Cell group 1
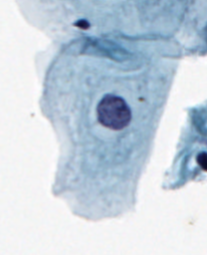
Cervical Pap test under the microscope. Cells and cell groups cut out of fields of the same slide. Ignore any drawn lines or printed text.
The finding here is intermediate squamous cell(s).
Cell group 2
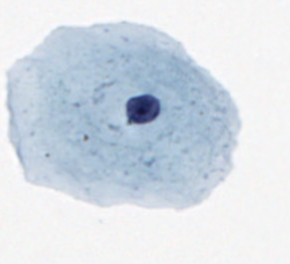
Read as intermediate squamous cell(s).
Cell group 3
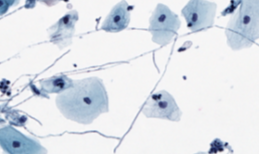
Interpretation: Candida spp.